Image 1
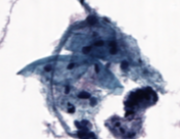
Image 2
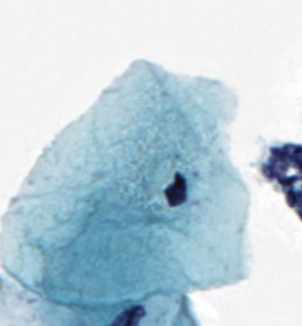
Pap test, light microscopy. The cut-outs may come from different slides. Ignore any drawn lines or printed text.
Image 1: Gardnerella vaginalis
Image 2: superficial squamous cell(s)